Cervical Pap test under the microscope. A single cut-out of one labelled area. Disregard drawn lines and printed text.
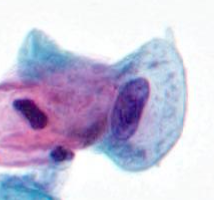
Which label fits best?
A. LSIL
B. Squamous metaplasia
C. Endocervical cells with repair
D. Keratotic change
A. LSIL